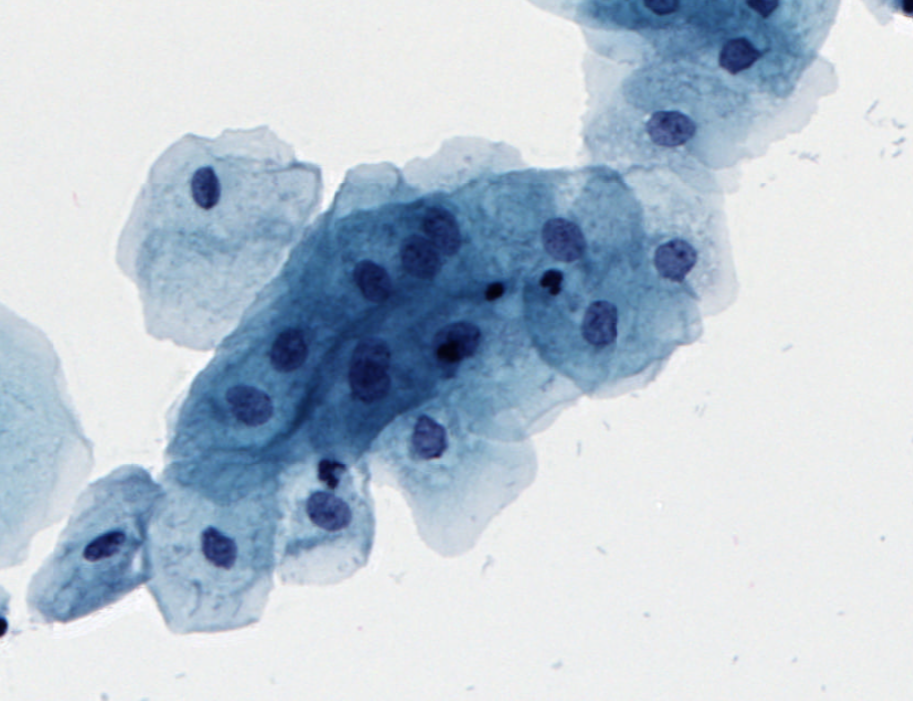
Gynecologic cytology (Pap test).
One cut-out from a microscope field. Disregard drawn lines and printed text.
Finding: intermediate squamous cell(s)
Category: normal cellular component